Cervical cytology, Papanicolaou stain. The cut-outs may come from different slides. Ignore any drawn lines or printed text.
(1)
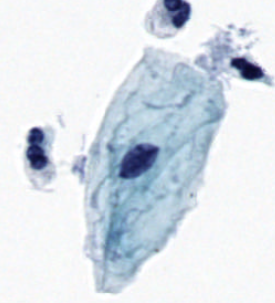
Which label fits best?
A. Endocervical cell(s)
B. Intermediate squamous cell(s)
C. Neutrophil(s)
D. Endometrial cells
B. Intermediate squamous cell(s)
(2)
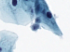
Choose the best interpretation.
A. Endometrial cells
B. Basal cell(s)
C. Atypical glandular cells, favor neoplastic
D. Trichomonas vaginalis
D. Trichomonas vaginalis
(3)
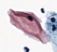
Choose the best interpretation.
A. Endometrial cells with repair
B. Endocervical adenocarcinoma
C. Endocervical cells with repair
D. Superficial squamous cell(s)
D. Superficial squamous cell(s)